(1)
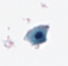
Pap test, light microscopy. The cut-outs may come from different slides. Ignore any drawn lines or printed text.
Seen here: parabasal cell(s) (category: normal cellular component).
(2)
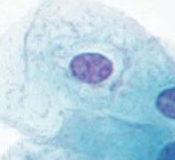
Read as intermediate squamous cell(s).
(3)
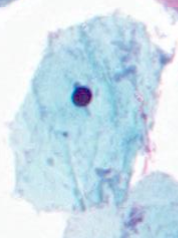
Superficial squamous cell(s). Category: normal cellular component.